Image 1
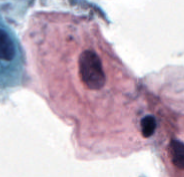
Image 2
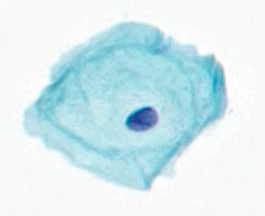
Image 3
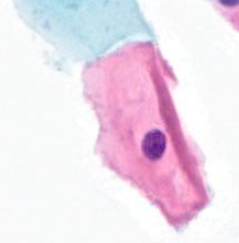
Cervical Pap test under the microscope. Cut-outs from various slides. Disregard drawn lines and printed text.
{"image_1": "intermediate squamous cell(s)", "image_2": "intermediate squamous cell(s)", "image_3": "superficial squamous cell(s)"}